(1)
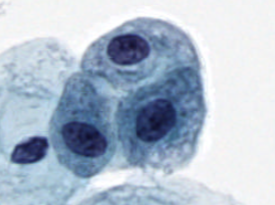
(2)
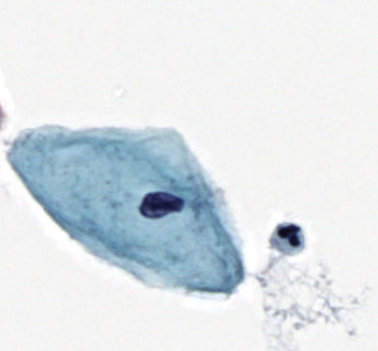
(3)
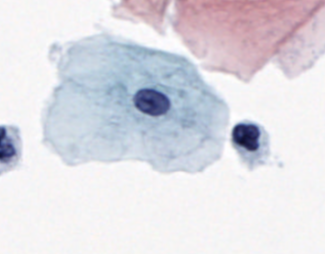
Cervical Pap test under the microscope.
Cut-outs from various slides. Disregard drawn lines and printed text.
Image 1: squamous metaplasia
Image 2: intermediate squamous cell(s)
Image 3: intermediate squamous cell(s)